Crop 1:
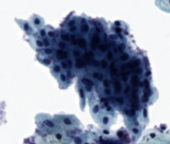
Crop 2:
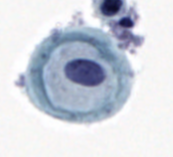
Pap test, light microscopy.
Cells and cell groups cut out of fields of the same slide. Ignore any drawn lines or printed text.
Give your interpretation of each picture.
Crop 1: squamous metaplasia
Crop 2: parabasal cell(s)